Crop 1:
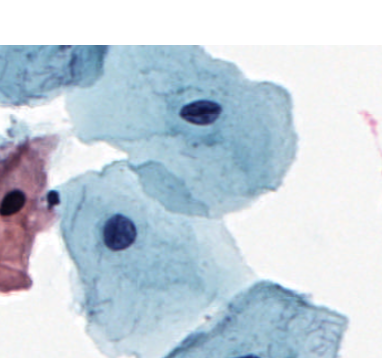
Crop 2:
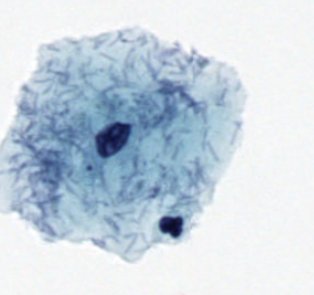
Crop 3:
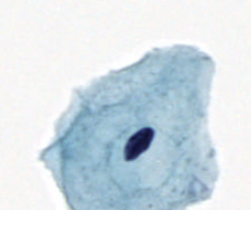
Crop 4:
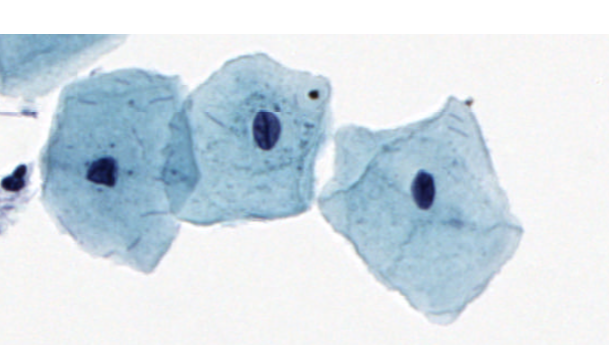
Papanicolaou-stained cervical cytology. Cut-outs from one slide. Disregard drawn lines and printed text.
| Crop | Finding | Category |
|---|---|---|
| 1 | intermediate squamous cell(s) | normal cellular component |
| 2 | intermediate squamous cell(s) | normal cellular component |
| 3 | intermediate squamous cell(s) | normal cellular component |
| 4 | intermediate squamous cell(s) | normal cellular component |